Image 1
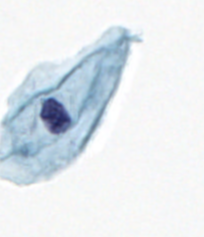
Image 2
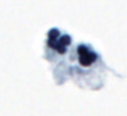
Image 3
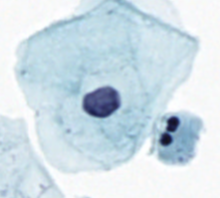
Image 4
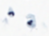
Papanicolaou-stained cervical cytology.
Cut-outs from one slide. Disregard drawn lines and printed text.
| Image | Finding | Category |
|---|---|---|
| 1 | intermediate squamous cell(s) | normal cellular component |
| 2 | polymorphonuclear neutrophil(s) | - |
| 3 | intermediate squamous cell(s) | normal cellular component |
| 4 | polymorphonuclear neutrophil(s) | - |